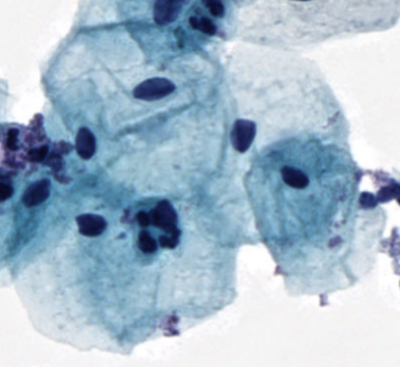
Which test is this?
Pap test, light microscopy.
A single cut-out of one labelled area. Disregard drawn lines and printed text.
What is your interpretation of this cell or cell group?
This shows intermediate squamous cell(s).